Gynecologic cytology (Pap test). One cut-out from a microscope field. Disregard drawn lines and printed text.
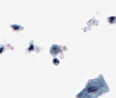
The finding here is Trichomonas vaginalis.